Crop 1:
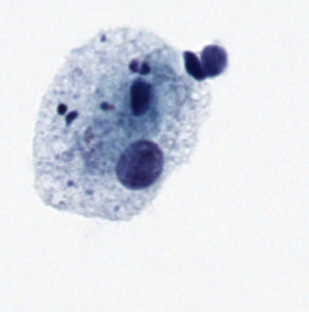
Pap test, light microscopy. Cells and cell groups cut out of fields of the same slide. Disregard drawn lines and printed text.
Seen here: intermediate squamous cell(s) (category: normal cellular component).
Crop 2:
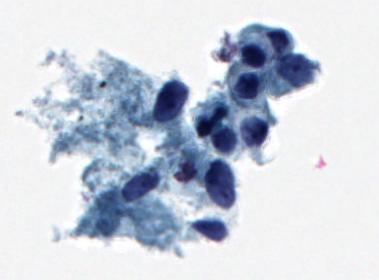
The finding here is endocervical cell(s).
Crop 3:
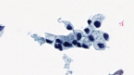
Endocervical cell(s). Category: normal cellular component.
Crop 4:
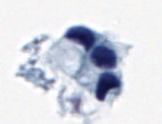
Interpretation: endocervical cell(s).
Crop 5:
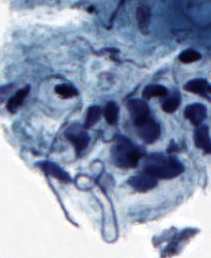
Seen here: endocervical cell(s) (category: normal cellular component).